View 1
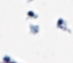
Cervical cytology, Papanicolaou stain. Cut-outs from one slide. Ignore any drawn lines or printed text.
Finding: Trichomonas vaginalis
Category: organism
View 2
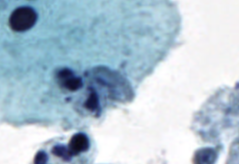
Finding: Trichomonas vaginalis
Category: organism